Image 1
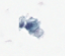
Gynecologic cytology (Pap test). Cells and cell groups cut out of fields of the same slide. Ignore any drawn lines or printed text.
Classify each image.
Interpretation: Trichomonas vaginalis.
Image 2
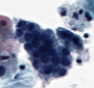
Endocervical cell(s). Category: normal cellular component.